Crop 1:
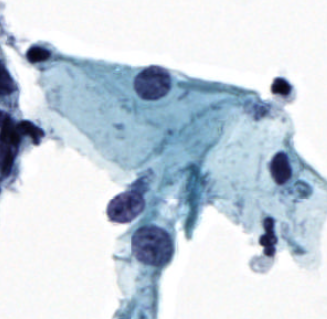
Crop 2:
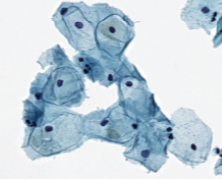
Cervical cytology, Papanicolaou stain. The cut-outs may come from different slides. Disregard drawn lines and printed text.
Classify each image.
Crop 1: intermediate squamous cell(s)
Crop 2: intermediate squamous cell(s)